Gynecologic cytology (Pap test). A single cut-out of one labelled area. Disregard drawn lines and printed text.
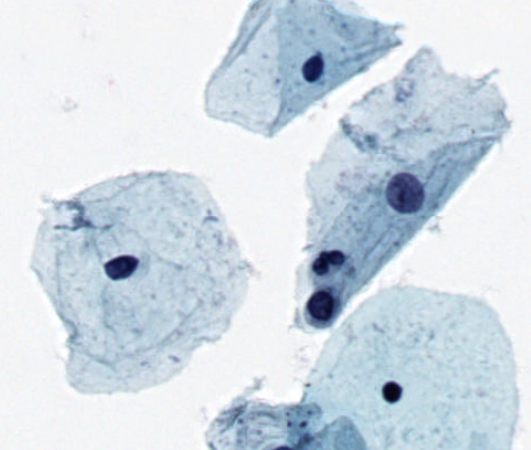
Interpretation: intermediate squamous cell(s).